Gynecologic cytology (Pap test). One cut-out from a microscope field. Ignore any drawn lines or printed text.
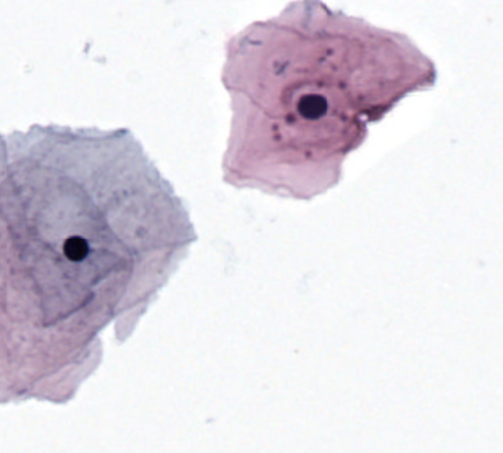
{"finding": "superficial squamous cell(s)", "category": "normal cellular component"}